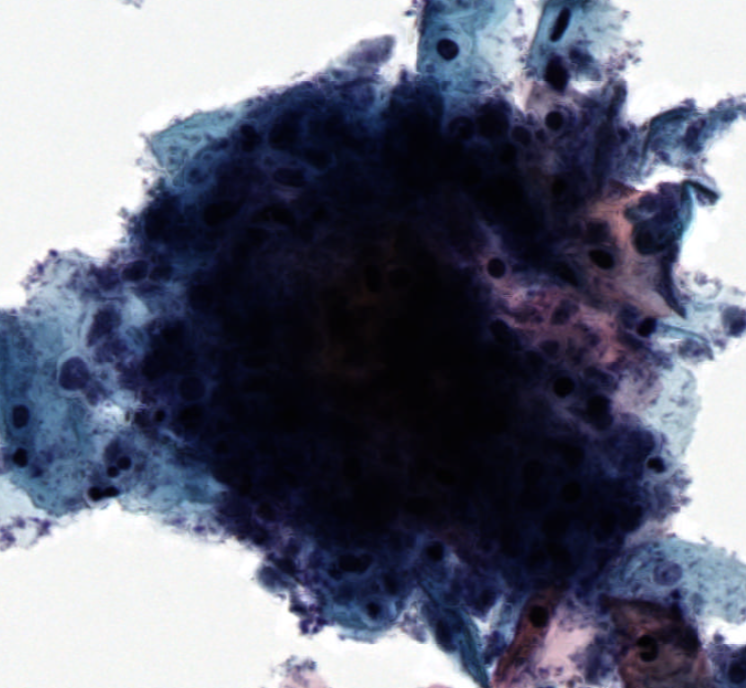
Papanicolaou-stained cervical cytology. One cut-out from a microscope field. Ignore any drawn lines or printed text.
Read as Gardnerella vaginalis (shift in flora suggestive of bacterial vaginosis).